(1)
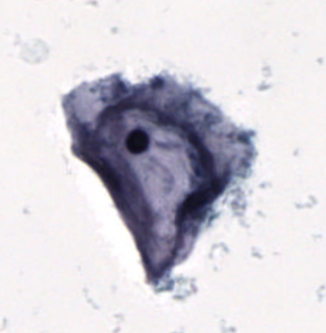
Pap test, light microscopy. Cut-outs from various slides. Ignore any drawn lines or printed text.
Finding: superficial squamous cell(s)
Category: normal cellular component
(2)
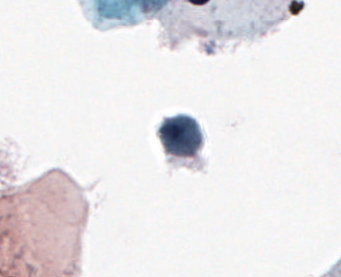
Finding: Trichomonas vaginalis
Category: organism
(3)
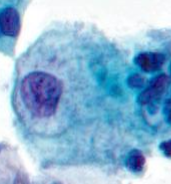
Finding: low-grade squamous intraepithelial lesion (LSIL)
Category: epithelial cell abnormality, squamous
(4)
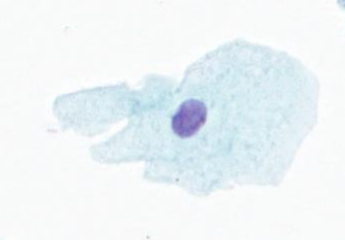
Finding: intermediate squamous cell(s)
Category: normal cellular component
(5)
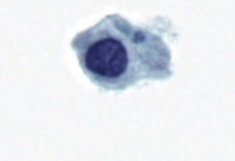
Finding: ASC-US
Category: epithelial cell abnormality, squamous